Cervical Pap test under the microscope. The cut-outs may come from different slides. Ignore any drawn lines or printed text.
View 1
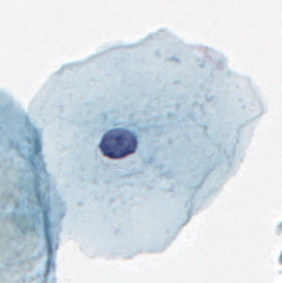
Finding: intermediate squamous cell(s)
Category: normal cellular component
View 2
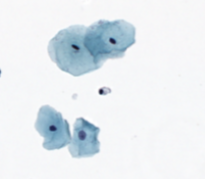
Finding: intermediate squamous cell(s)
Category: normal cellular component
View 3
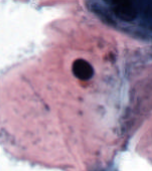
Finding: superficial squamous cell(s)
Category: normal cellular component
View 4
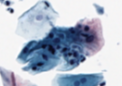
Finding: intermediate squamous cell(s)
Category: normal cellular component
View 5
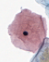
Finding: superficial squamous cell(s)
Category: normal cellular component
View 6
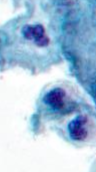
Finding: neutrophil(s)
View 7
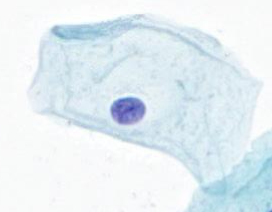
Finding: intermediate squamous cell(s)
Category: normal cellular component
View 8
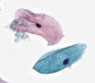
Finding: superficial squamous cell(s)
Category: normal cellular component